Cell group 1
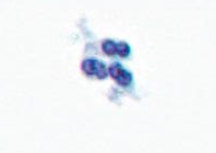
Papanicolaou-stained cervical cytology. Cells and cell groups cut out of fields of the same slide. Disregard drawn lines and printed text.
{"finding": "neutrophil(s)"}
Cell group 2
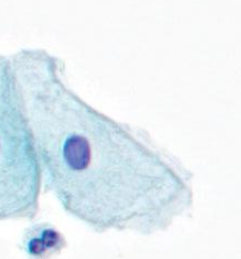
{"finding": "ASC-US", "category": "epithelial cell abnormality, squamous"}
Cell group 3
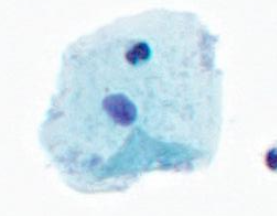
{"finding": "intermediate squamous cell(s)", "category": "normal cellular component"}